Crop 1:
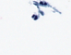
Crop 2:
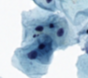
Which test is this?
Papanicolaou-stained cervical cytology.
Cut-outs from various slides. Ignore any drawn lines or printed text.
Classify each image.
Crop 1: polymorphonuclear neutrophil(s)
Crop 2: intermediate squamous cell(s)